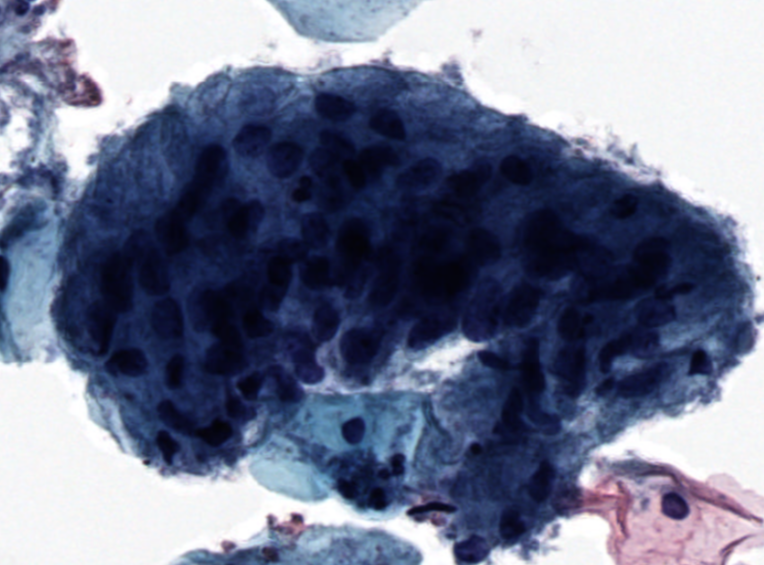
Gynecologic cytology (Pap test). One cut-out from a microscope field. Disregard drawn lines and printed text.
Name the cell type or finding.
Endocervical cell(s).